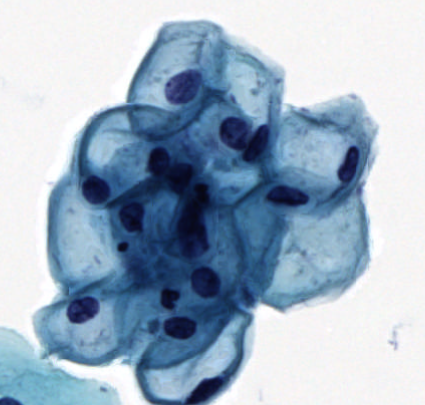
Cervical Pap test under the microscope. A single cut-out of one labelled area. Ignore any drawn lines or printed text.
The finding here is intermediate squamous cell(s).